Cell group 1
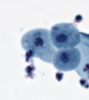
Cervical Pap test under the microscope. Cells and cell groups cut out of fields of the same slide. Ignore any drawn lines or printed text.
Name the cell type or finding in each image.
Squamous metaplasia.
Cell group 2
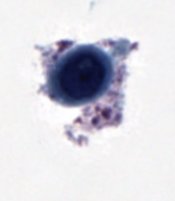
Atypical squamous cells, cannot exclude HSIL (ASC-H). Category: epithelial cell abnormality, squamous.
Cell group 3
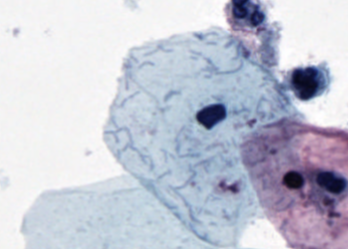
Intermediate squamous cell(s). Category: normal cellular component.
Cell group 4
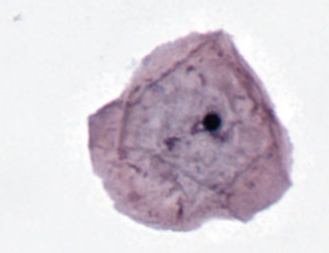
Superficial squamous cell(s).
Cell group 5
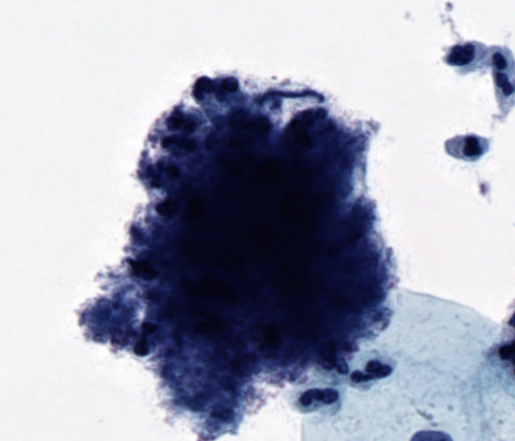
Interpretation: bacteria morphologically consistent with Actinomyces spp.